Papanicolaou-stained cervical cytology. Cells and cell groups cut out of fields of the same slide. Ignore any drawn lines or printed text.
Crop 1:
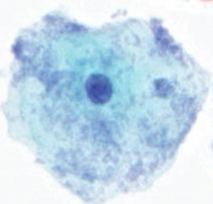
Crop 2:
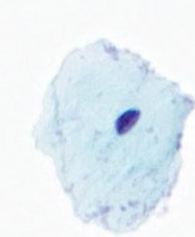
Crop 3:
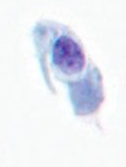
Crop 1: intermediate squamous cell(s)
Crop 2: intermediate squamous cell(s)
Crop 3: endocervical glandular cell(s)